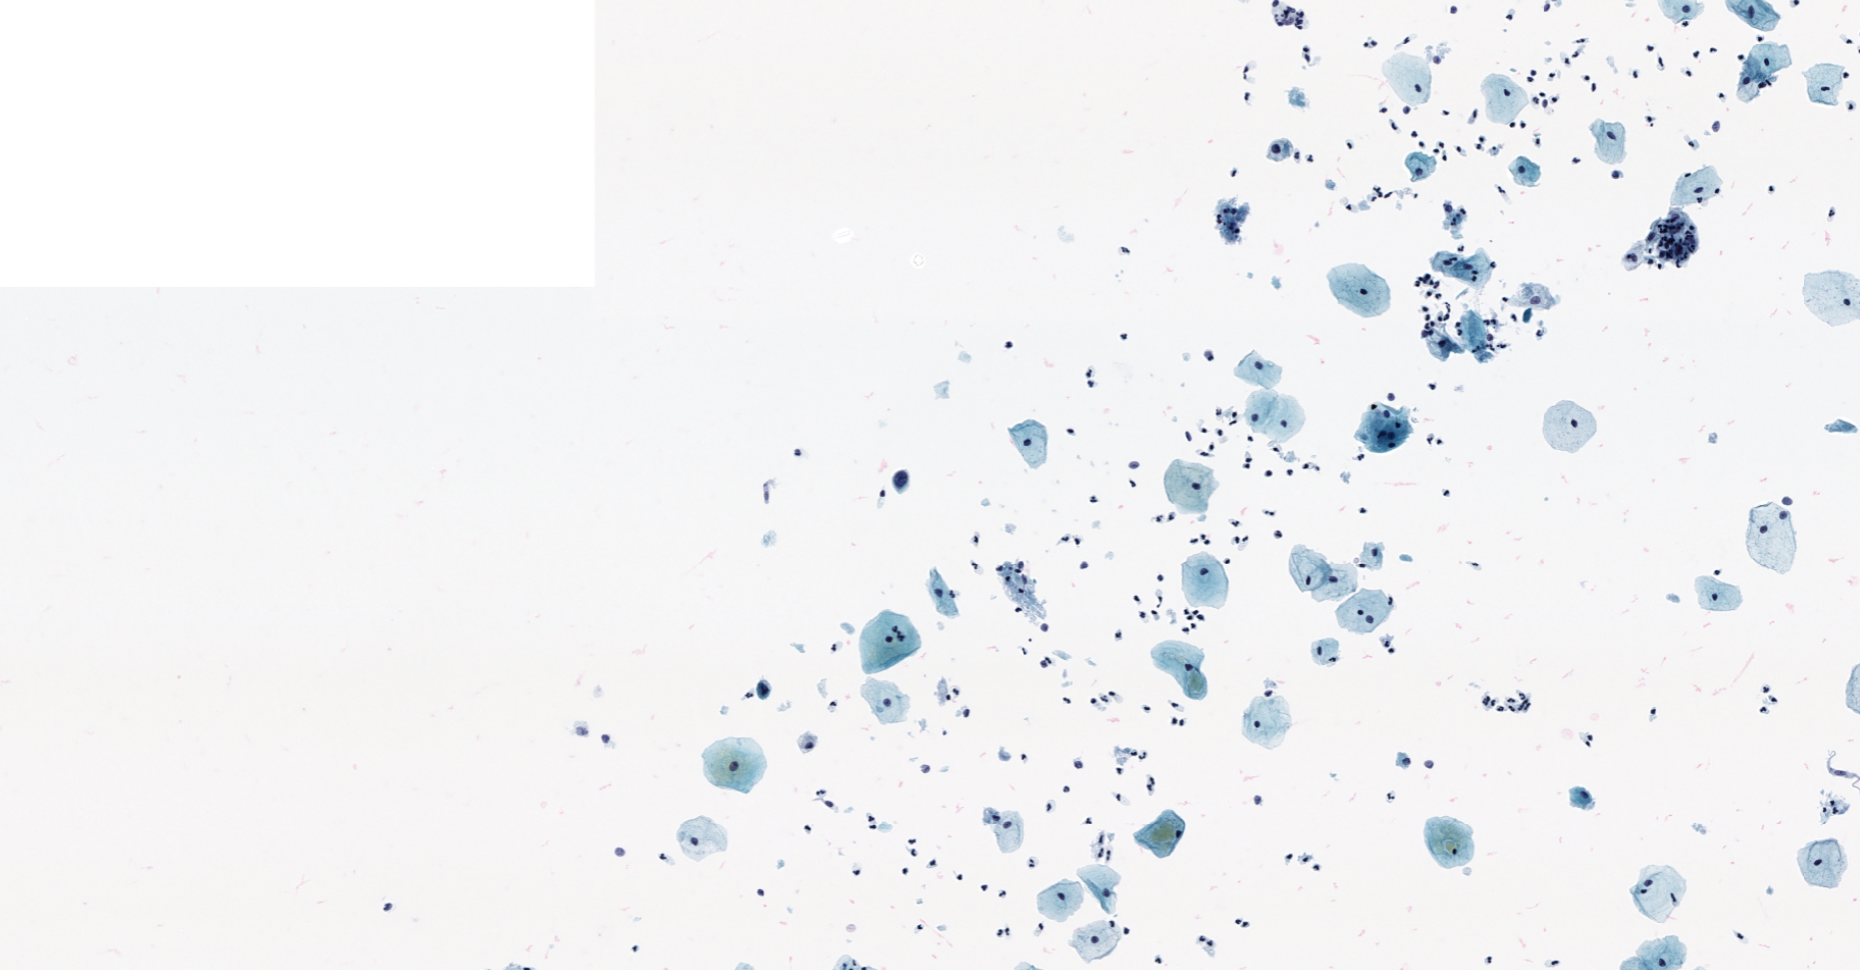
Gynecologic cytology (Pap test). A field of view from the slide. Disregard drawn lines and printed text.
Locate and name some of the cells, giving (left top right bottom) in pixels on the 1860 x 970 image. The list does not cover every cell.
Atypical squamous cells, cannot exclude HSIL (ASC-H) at (835 436 992 530)
Pregnancy-associated change at (1080 785 1228 899)
Atypical squamous cells of undetermined significance (ASC-US) at (1245 123 1331 187)